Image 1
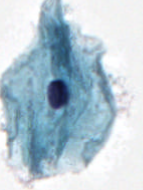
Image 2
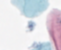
Cervical Pap test under the microscope.
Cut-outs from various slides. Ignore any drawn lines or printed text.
Image 1: intermediate squamous cell(s)
Image 2: Trichomonas vaginalis